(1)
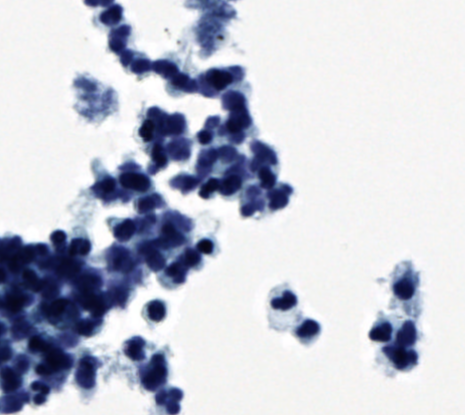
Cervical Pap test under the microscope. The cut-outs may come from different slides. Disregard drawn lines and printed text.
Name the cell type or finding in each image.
The finding here is neutrophil(s).
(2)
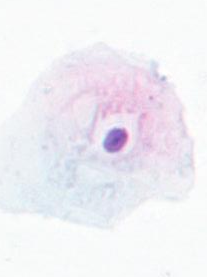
Read as squamous cell(s) with a perinuclear halo.
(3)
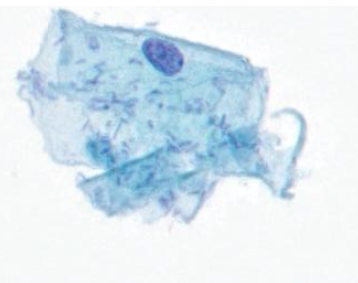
Intermediate squamous cell(s).
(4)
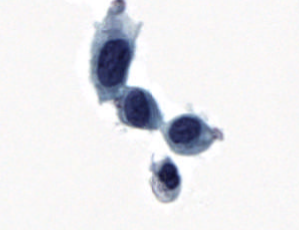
Seen here: endocervical glandular cell(s) (category: normal cellular component).